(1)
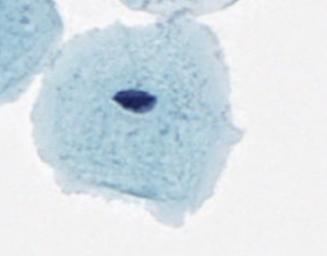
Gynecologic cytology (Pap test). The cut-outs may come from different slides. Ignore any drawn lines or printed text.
Interpretation: intermediate squamous cell(s).
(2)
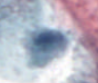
Interpretation: Trichomonas vaginalis.